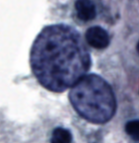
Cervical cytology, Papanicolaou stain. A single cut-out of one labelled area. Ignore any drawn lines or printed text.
This shows endometrial cells.